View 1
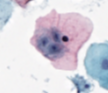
Gynecologic cytology (Pap test).
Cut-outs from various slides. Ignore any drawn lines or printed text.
Trichomonas vaginalis. Category: organism.
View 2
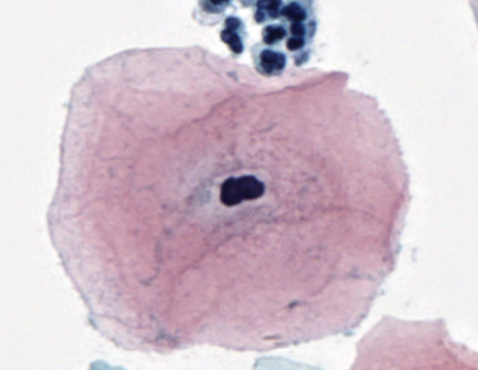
Seen here: superficial squamous cell(s) (category: normal cellular component).
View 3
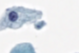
Interpretation: Trichomonas vaginalis.
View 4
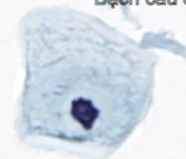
Seen here: intermediate squamous cell(s) (category: normal cellular component).
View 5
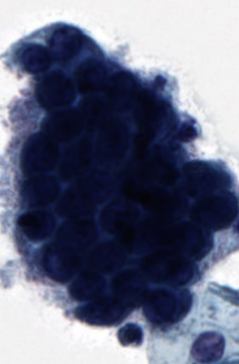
Endocervical cell(s).
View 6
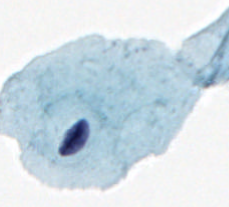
Read as intermediate squamous cell(s).